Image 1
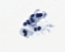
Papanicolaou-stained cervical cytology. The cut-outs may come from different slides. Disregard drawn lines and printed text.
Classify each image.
Interpretation: polymorphonuclear neutrophil(s).
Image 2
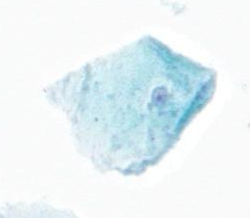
Interpretation: Trichomonas vaginalis.
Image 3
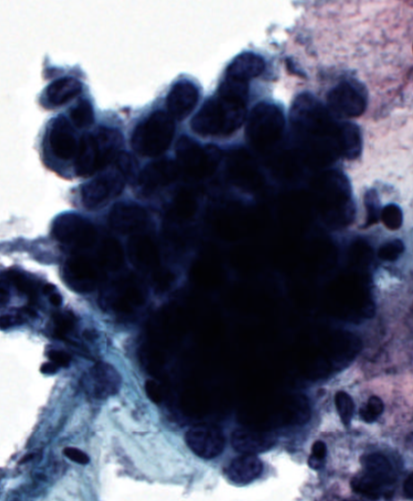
HSIL. Category: epithelial cell abnormality, squamous.
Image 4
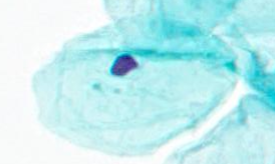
Superficial squamous cell(s).